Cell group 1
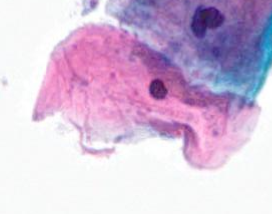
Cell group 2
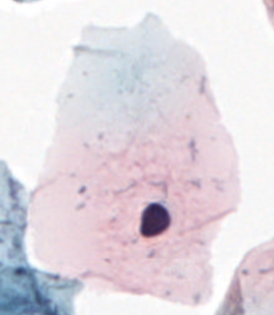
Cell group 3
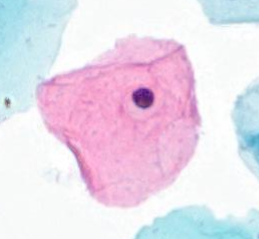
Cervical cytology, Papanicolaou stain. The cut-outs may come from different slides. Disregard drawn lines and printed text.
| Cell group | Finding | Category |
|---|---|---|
| 1 | superficial squamous cell(s) | normal cellular component |
| 2 | superficial squamous cell(s) | normal cellular component |
| 3 | superficial squamous cell(s) | normal cellular component |